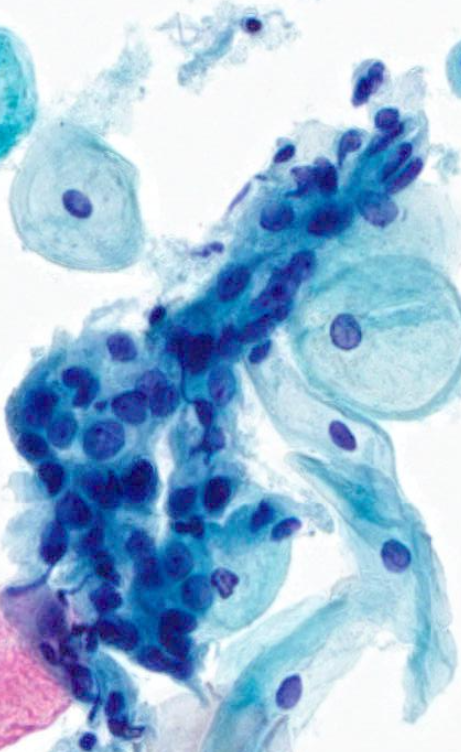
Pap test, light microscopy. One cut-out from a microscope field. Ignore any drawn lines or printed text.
Interpretation: endocervical cell(s).